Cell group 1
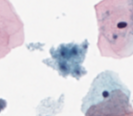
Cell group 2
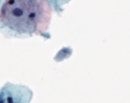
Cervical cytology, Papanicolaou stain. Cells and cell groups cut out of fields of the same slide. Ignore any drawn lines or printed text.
Cell group 1: Trichomonas vaginalis
Cell group 2: Trichomonas vaginalis